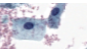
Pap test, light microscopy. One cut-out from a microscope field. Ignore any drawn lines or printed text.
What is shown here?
Squamous metaplasia.